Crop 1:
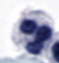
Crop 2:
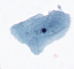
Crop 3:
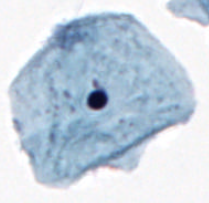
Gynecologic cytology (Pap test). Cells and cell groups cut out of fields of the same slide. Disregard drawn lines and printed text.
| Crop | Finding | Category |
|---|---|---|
| 1 | neutrophil(s) | - |
| 2 | superficial squamous cell(s) | normal cellular component |
| 3 | superficial squamous cell(s) | normal cellular component |